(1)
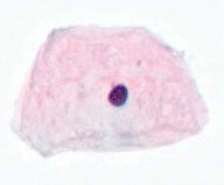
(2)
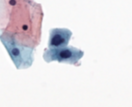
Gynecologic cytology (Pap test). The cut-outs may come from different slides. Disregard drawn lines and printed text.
Image 1: superficial squamous cell(s)
Image 2: LSIL